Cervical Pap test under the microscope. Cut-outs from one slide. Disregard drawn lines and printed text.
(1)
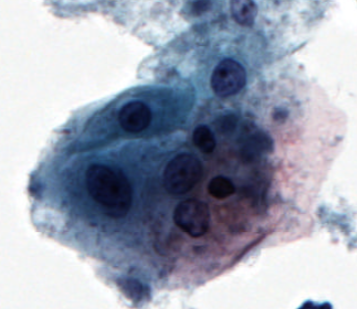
Seen here: squamous metaplasia (category: non-neoplastic finding).
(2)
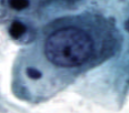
Seen here: squamous metaplasia (category: non-neoplastic finding).
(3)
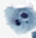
Interpretation: squamous cell(s) with a perinuclear halo.